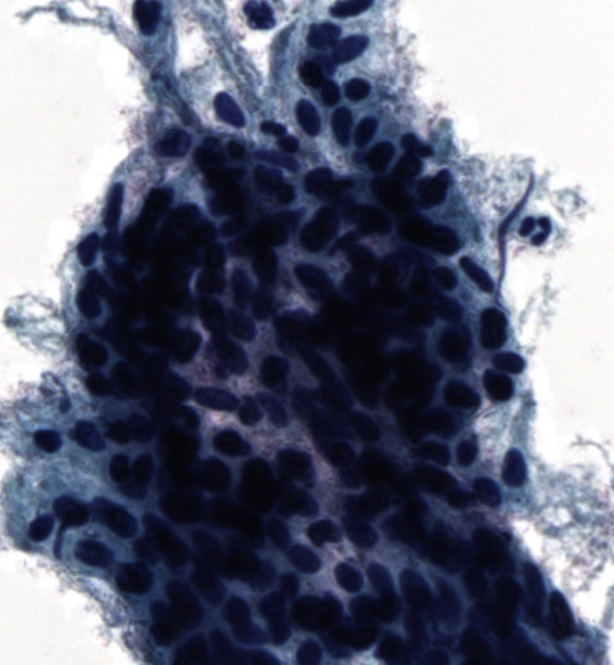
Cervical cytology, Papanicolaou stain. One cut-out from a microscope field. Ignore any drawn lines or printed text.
Finding: HSIL
Category: epithelial cell abnormality, squamous